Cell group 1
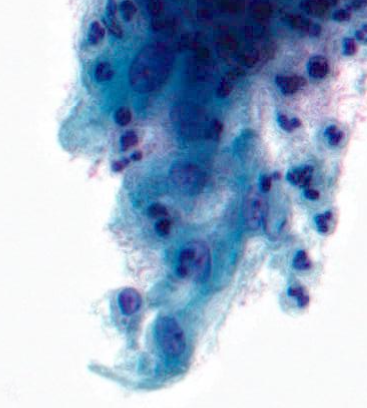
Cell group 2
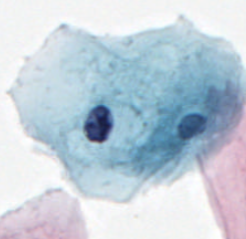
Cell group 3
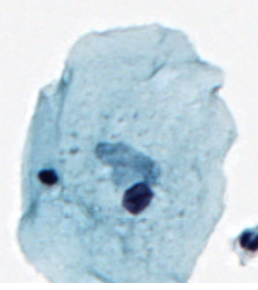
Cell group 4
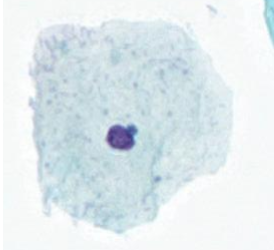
Papanicolaou-stained cervical cytology.
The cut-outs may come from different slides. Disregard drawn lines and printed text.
Cell group 1: squamous cell(s) with repair
Cell group 2: intermediate squamous cell(s)
Cell group 3: intermediate squamous cell(s)
Cell group 4: superficial squamous cell(s)